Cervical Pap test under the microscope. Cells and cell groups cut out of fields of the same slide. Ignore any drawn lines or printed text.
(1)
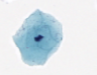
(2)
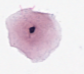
{"image_1": "intermediate squamous cell(s)", "image_2": "superficial squamous cell(s)"}